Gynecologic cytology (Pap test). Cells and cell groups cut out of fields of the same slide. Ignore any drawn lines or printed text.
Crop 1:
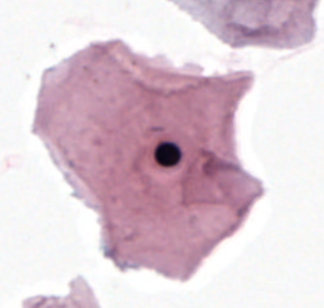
Read as superficial squamous cell(s).
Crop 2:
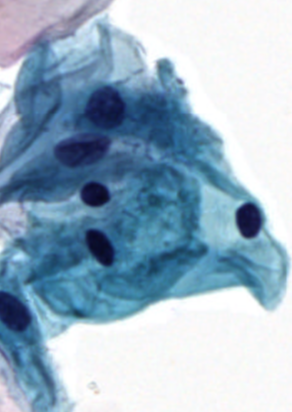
Seen here: intermediate squamous cell(s) (category: normal cellular component).
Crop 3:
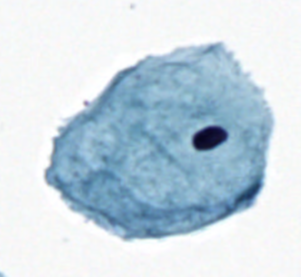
Read as superficial squamous cell(s).
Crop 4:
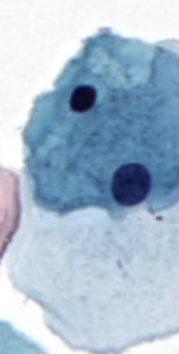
This shows intermediate squamous cell(s).
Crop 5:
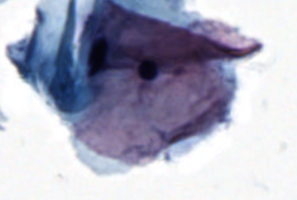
Read as superficial squamous cell(s).